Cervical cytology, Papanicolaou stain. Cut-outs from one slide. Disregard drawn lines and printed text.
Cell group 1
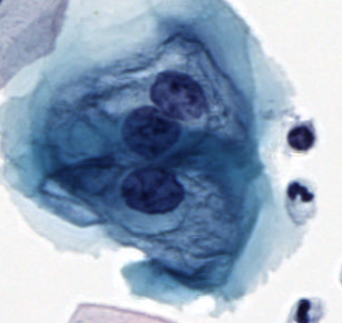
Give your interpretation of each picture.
Seen here: LSIL (category: epithelial cell abnormality, squamous).
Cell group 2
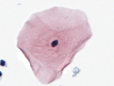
The finding here is superficial squamous cell(s).
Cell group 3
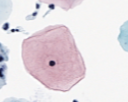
Interpretation: superficial squamous cell(s).
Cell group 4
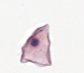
Seen here: atypical squamous cells of undetermined significance (ASC-US) (category: epithelial cell abnormality, squamous).